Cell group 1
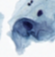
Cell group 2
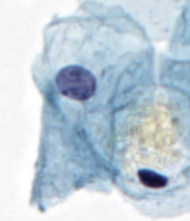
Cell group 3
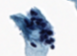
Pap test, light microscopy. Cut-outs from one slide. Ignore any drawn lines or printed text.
Cell group 1: LSIL
Cell group 2: intermediate squamous cell(s)
Cell group 3: endocervical glandular cell(s)